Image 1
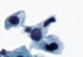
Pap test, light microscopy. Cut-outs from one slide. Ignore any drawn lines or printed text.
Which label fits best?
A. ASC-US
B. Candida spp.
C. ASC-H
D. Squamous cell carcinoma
C. ASC-H
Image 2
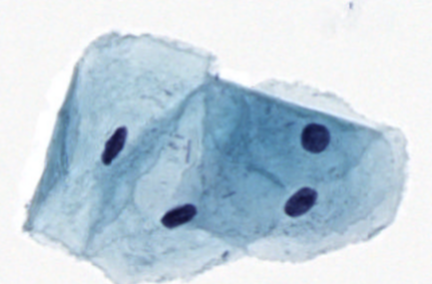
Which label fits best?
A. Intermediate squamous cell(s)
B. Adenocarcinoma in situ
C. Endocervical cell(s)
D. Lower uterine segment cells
A. Intermediate squamous cell(s)